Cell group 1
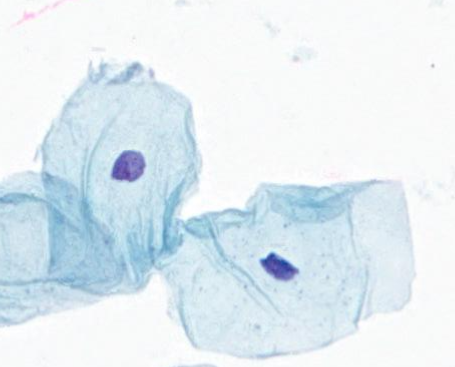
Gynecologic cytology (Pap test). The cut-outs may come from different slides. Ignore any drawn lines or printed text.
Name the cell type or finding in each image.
Intermediate squamous cell(s). Category: normal cellular component.
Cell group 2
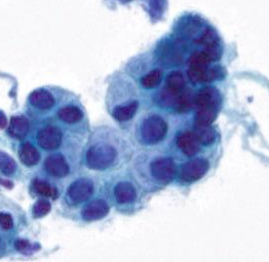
Endocervical cell(s).
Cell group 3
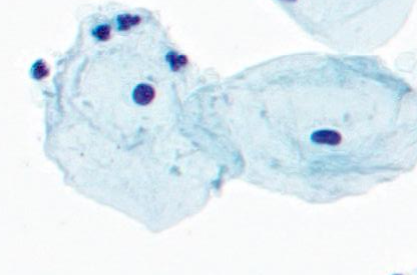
Superficial squamous cell(s). Category: normal cellular component.